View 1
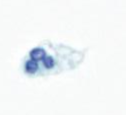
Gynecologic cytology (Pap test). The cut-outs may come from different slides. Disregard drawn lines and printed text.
Neutrophil(s).
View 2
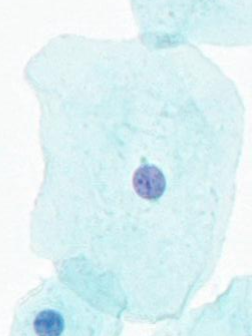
Read as intermediate squamous cell(s).
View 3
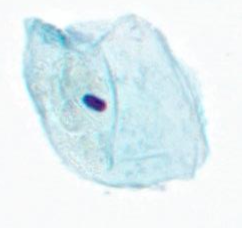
Superficial squamous cell(s). Category: normal cellular component.